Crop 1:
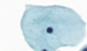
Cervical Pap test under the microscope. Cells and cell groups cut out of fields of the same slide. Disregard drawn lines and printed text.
The finding here is superficial squamous cell(s).
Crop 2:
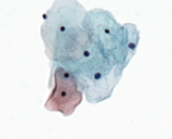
Interpretation: superficial squamous cell(s).
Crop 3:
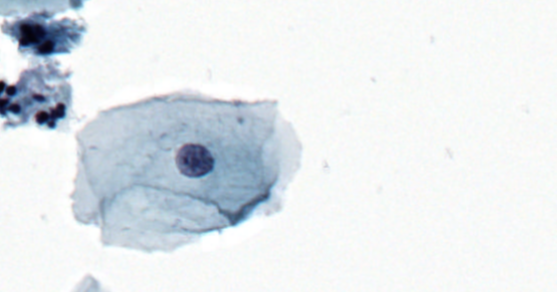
Seen here: intermediate squamous cell(s) (category: normal cellular component).
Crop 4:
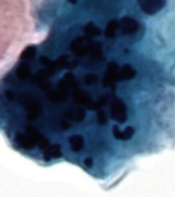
Read as neutrophil(s).
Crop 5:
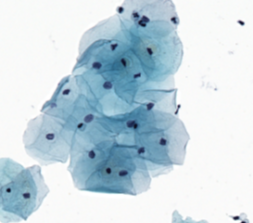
Read as intermediate squamous cell(s).
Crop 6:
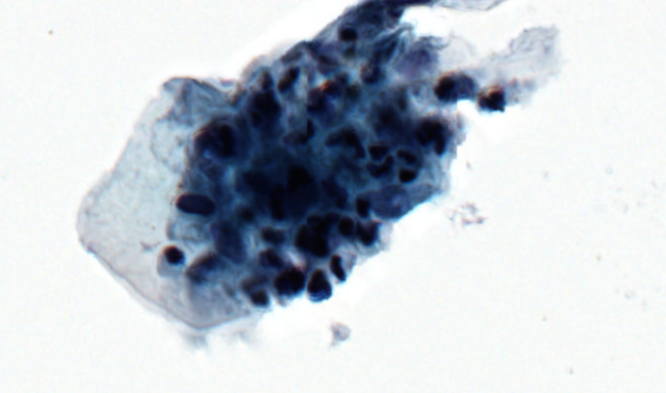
Interpretation: neutrophil(s).
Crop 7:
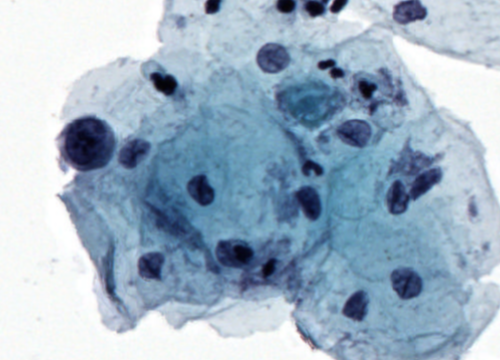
Seen here: intermediate squamous cell(s) (category: normal cellular component).
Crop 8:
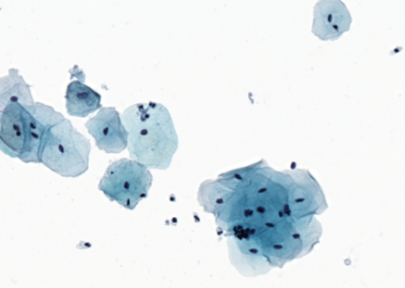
Read as superficial squamous cell(s).